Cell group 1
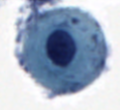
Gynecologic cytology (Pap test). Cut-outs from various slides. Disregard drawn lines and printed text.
Read as parabasal cell(s).
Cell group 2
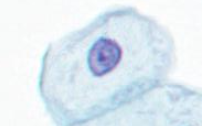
Interpretation: intermediate squamous cell(s).
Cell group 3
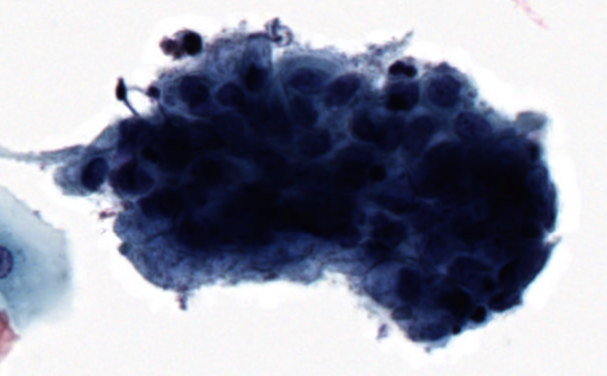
Endocervical cell(s).
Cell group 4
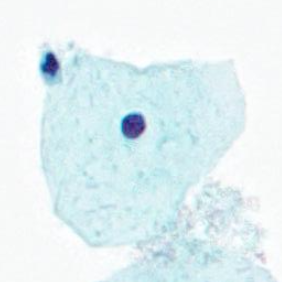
Seen here: superficial squamous cell(s) (category: normal cellular component).